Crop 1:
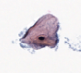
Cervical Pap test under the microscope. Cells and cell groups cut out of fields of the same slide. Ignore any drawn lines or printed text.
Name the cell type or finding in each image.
Superficial squamous cell(s). Category: normal cellular component.
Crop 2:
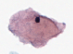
Seen here: superficial squamous cell(s) (category: normal cellular component).
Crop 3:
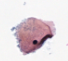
Seen here: superficial squamous cell(s) (category: normal cellular component).
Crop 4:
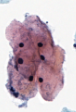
The finding here is superficial squamous cell(s).
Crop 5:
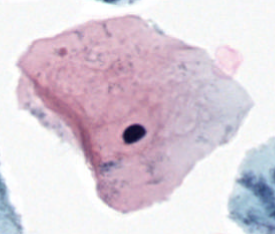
This shows superficial squamous cell(s).
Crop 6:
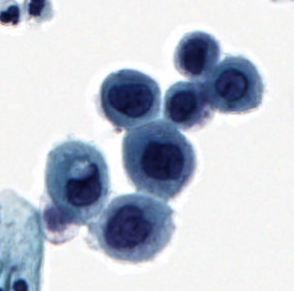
Interpretation: ASC-H.